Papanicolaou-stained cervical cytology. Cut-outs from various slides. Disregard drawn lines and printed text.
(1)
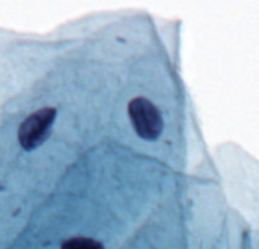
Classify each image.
Interpretation: intermediate squamous cell(s).
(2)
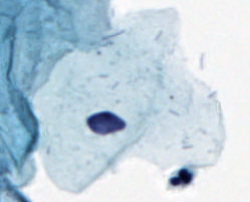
Intermediate squamous cell(s).
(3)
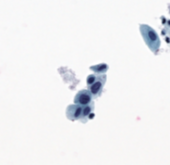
High-grade squamous intraepithelial lesion (HSIL).
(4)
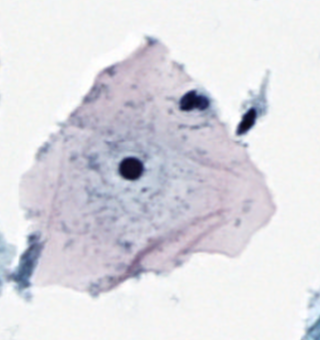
The finding here is superficial squamous cell(s).